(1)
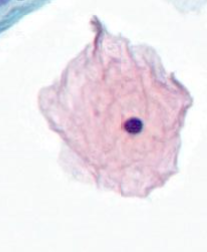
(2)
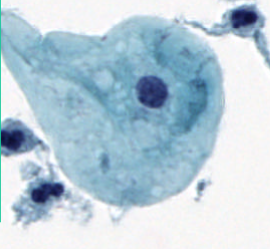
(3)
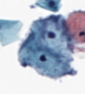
Pap test, light microscopy.
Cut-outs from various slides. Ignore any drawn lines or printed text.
Image 1: superficial squamous cell(s)
Image 2: intermediate squamous cell(s)
Image 3: Gardnerella vaginalis